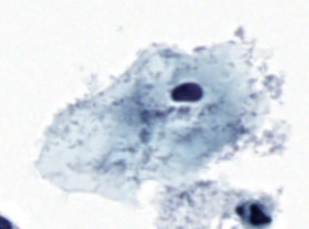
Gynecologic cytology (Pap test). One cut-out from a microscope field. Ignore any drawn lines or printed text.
Seen here: superficial squamous cell(s) (category: normal cellular component).